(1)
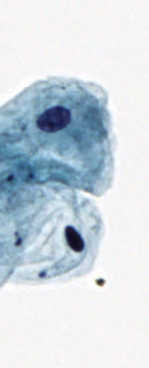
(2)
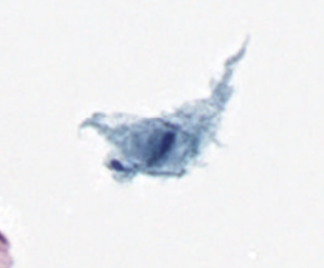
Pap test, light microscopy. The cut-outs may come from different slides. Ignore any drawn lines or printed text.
{"image_1": "intermediate squamous cell(s)", "image_2": "Trichomonas vaginalis"}